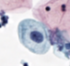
Cervical cytology, Papanicolaou stain.
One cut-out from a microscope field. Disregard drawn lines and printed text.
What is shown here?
Seen here: parabasal cell(s) (category: normal cellular component).